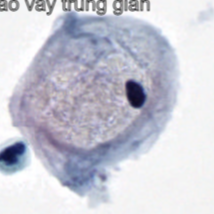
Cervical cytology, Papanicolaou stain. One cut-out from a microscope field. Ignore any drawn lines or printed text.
Finding: superficial squamous cell(s)
Category: normal cellular component